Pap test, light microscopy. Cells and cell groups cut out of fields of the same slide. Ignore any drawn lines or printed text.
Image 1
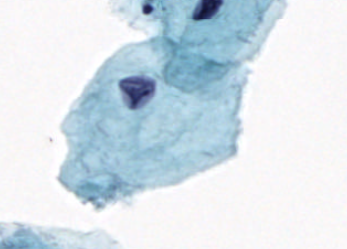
Finding: intermediate squamous cell(s)
Category: normal cellular component
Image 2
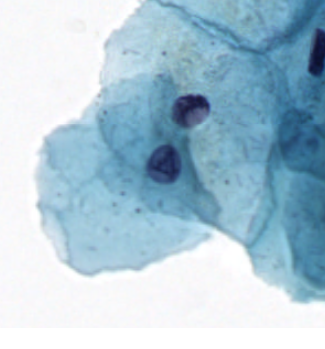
Finding: intermediate squamous cell(s)
Category: normal cellular component
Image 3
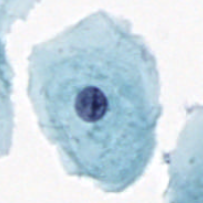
Finding: intermediate squamous cell(s)
Category: normal cellular component
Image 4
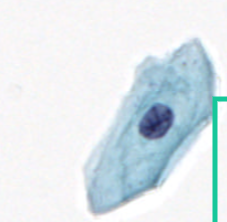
Finding: intermediate squamous cell(s)
Category: normal cellular component
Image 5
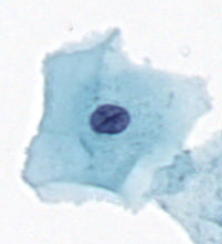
Finding: intermediate squamous cell(s)
Category: normal cellular component